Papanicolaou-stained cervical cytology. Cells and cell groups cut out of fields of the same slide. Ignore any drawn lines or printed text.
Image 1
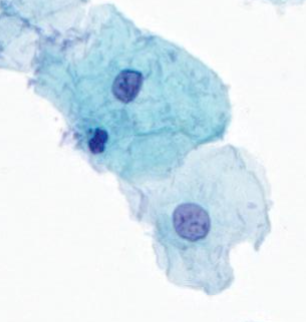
Finding: intermediate squamous cell(s)
Category: normal cellular component
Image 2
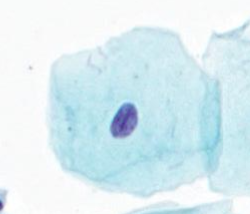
Finding: intermediate squamous cell(s)
Category: normal cellular component